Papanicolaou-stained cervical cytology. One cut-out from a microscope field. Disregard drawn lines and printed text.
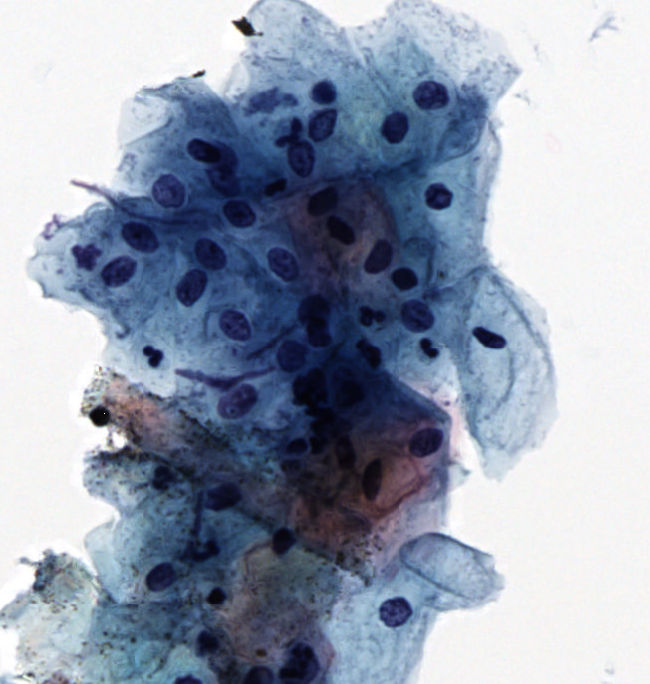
Finding: intermediate squamous cell(s)
Category: normal cellular component